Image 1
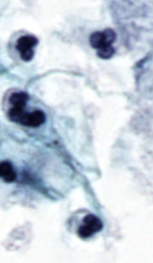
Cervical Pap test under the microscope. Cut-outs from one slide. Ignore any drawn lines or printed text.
Finding: polymorphonuclear neutrophil(s)
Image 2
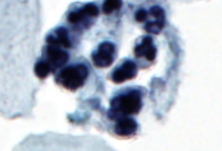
Finding: polymorphonuclear neutrophil(s)
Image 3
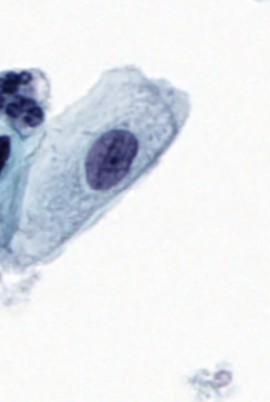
Finding: ASC-US
Category: epithelial cell abnormality, squamous
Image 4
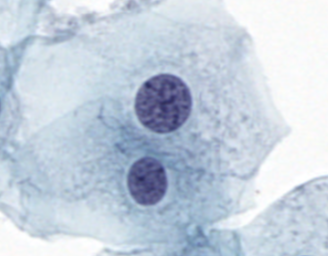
Finding: ASC-US
Category: epithelial cell abnormality, squamous